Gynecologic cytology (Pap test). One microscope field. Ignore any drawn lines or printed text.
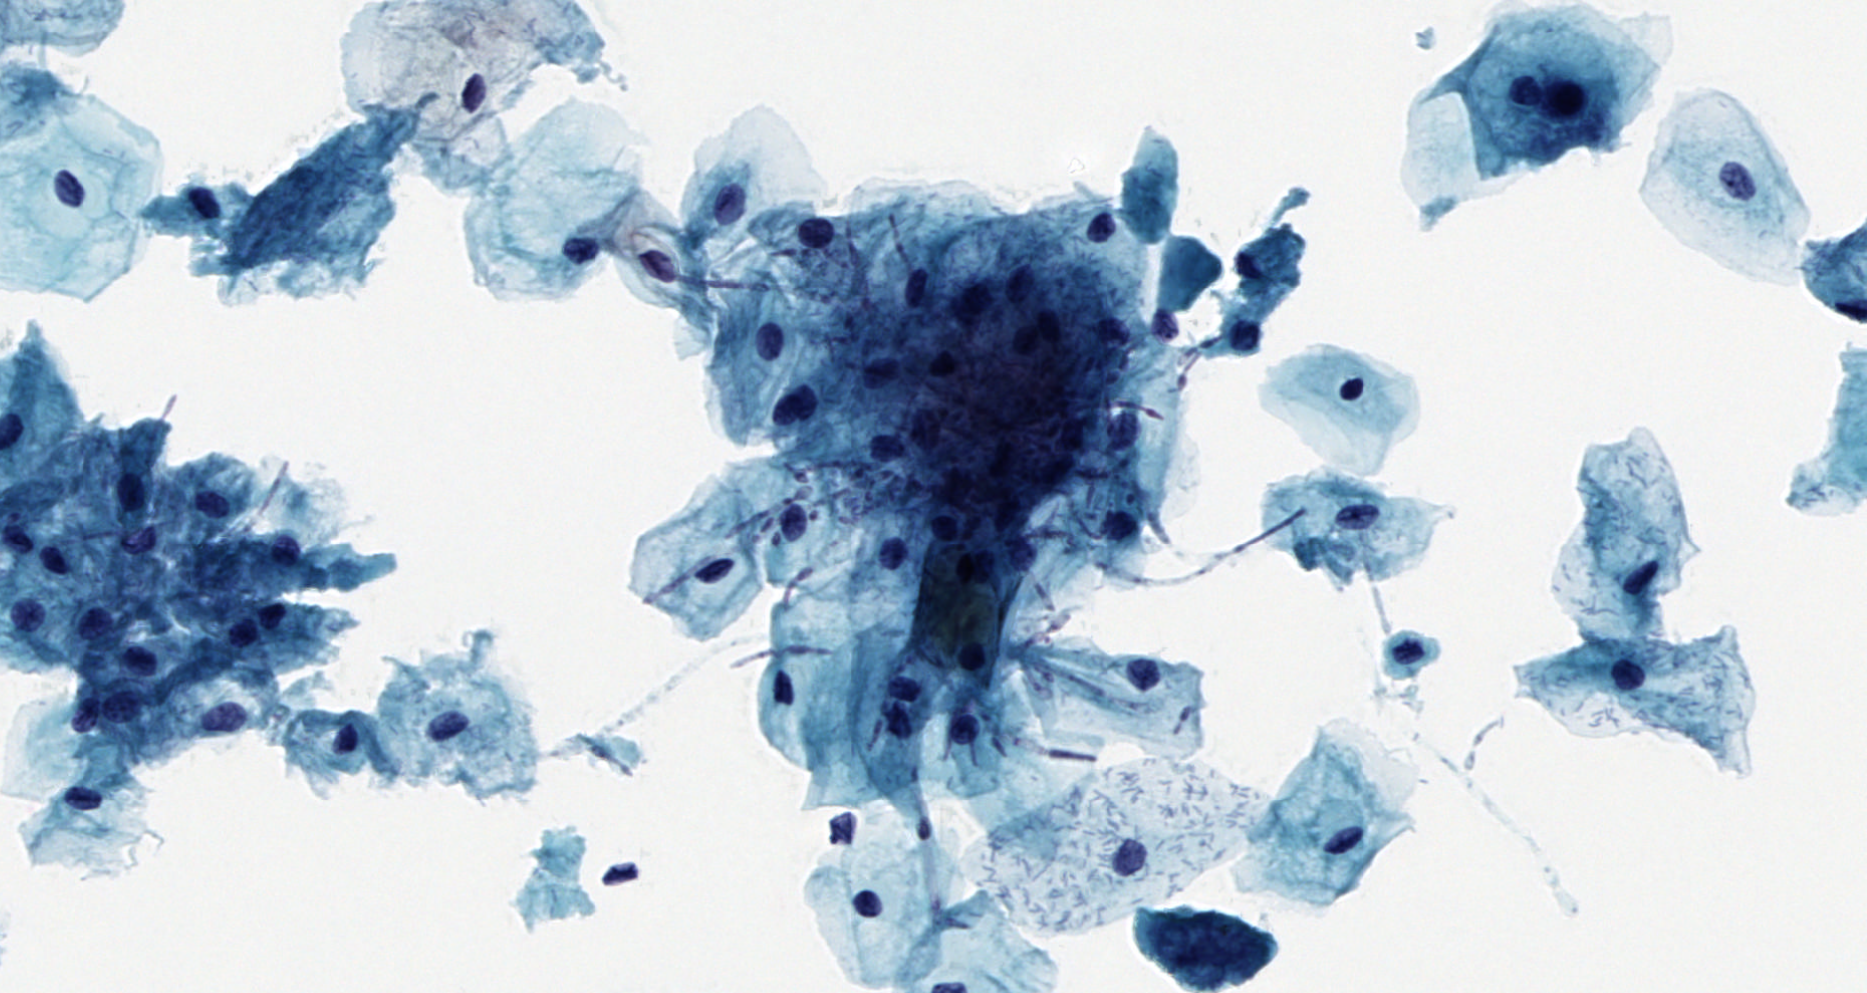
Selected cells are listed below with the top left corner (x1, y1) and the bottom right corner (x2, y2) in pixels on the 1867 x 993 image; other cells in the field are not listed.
Candida spp. at x1=67, y1=371, x2=357, y2=748
Candida spp. at x1=559, y1=125, x2=1602, y2=861
Intermediate squamous cell(s) at x1=1622, y1=49, x2=1819, y2=343